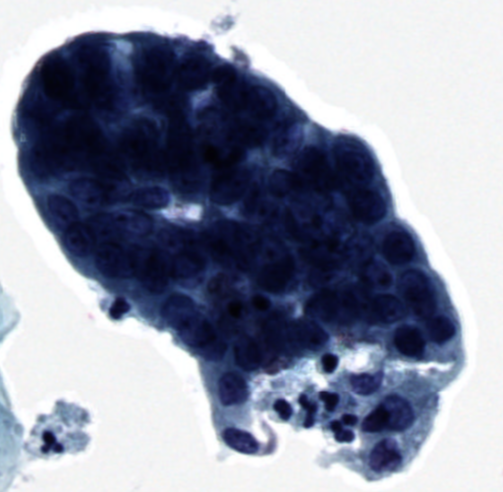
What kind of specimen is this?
Gynecologic cytology (Pap test).
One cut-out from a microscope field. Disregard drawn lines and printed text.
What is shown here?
Interpretation: endometrial cells.